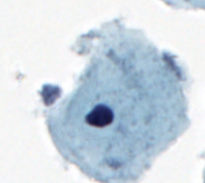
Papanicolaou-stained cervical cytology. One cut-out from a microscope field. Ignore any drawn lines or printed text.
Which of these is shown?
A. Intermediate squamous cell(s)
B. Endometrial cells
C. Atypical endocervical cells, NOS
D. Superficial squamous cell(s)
A. Intermediate squamous cell(s)